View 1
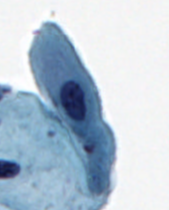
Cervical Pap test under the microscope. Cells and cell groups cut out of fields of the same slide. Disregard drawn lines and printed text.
Seen here: squamous metaplasia (category: non-neoplastic finding).
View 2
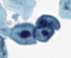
This shows pregnancy-associated change.
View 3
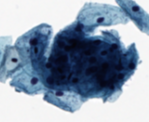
Interpretation: intermediate squamous cell(s).
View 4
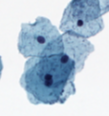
Read as intermediate squamous cell(s).